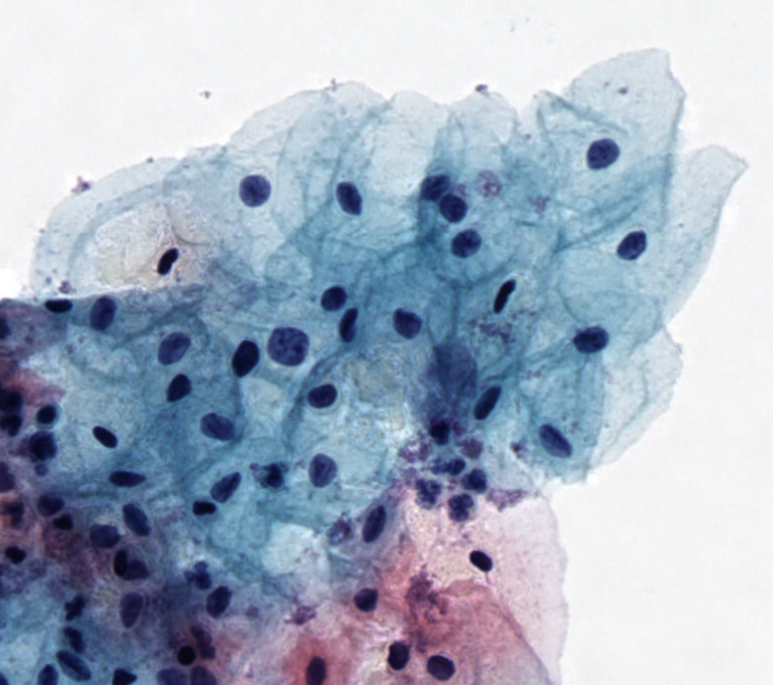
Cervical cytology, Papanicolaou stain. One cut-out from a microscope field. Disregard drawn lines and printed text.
Interpretation: intermediate squamous cell(s).